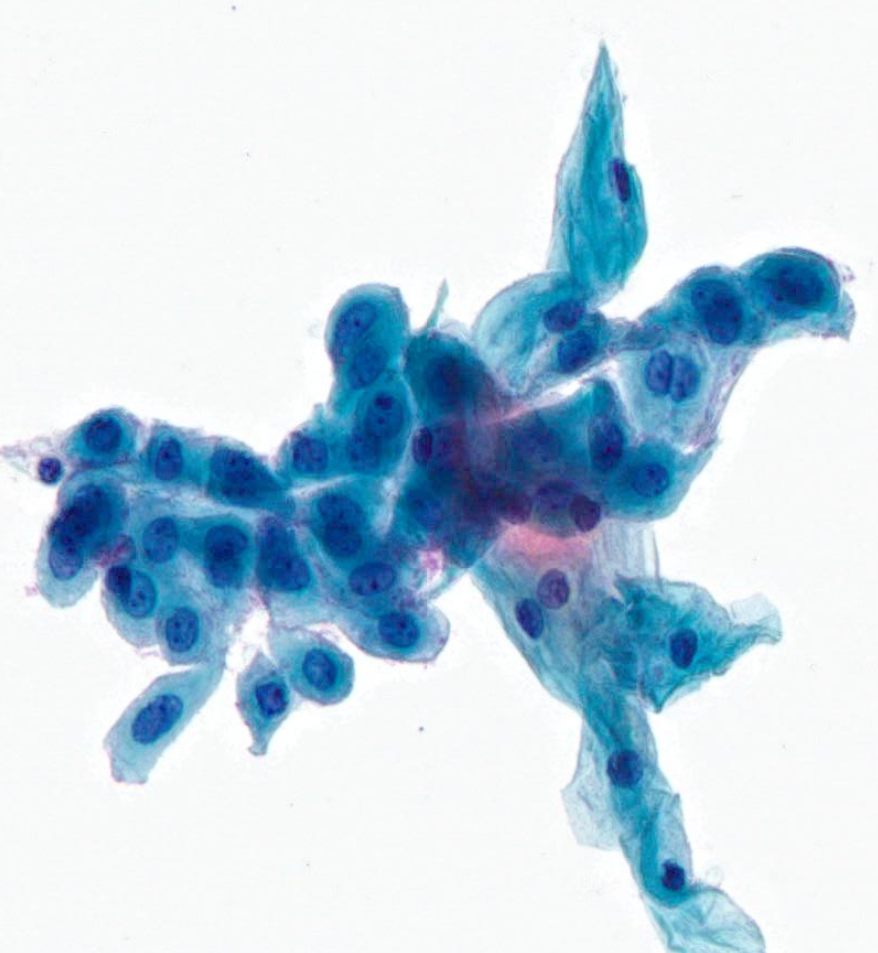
Cervical Pap test under the microscope.
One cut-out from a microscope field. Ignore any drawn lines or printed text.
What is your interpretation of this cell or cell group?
This shows squamous metaplasia.